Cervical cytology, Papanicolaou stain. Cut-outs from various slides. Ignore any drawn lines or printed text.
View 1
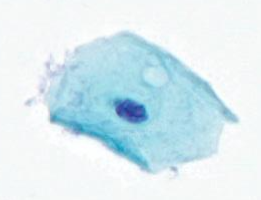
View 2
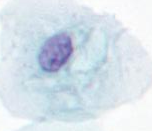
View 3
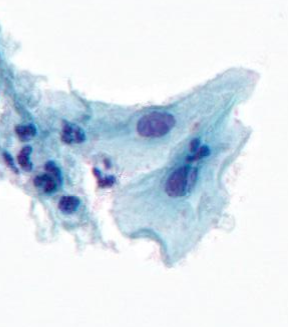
View 1: intermediate squamous cell(s)
View 2: intermediate squamous cell(s)
View 3: intermediate squamous cell(s)